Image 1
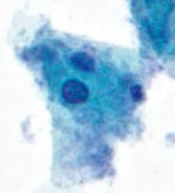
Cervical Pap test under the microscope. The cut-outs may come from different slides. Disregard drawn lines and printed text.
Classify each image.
Gardnerella vaginalis (shift in flora suggestive of bacterial vaginosis).
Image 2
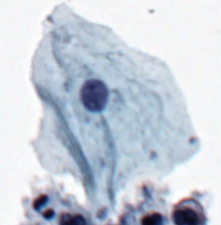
Intermediate squamous cell(s). Category: normal cellular component.
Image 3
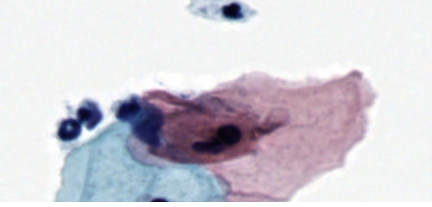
Superficial squamous cell(s). Category: normal cellular component.
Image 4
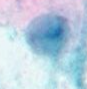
Interpretation: Trichomonas vaginalis.